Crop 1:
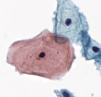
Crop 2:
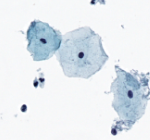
Pap test, light microscopy.
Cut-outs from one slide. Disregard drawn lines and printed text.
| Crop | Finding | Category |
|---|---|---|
| 1 | superficial squamous cell(s) | normal cellular component |
| 2 | superficial squamous cell(s) | normal cellular component |